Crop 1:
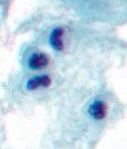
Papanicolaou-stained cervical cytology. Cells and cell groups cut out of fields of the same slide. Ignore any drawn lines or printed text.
Polymorphonuclear neutrophil(s).
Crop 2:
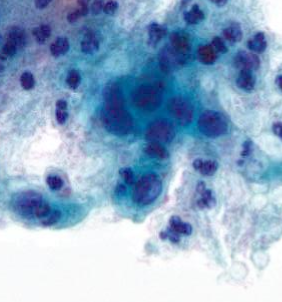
Read as squamous metaplasia.